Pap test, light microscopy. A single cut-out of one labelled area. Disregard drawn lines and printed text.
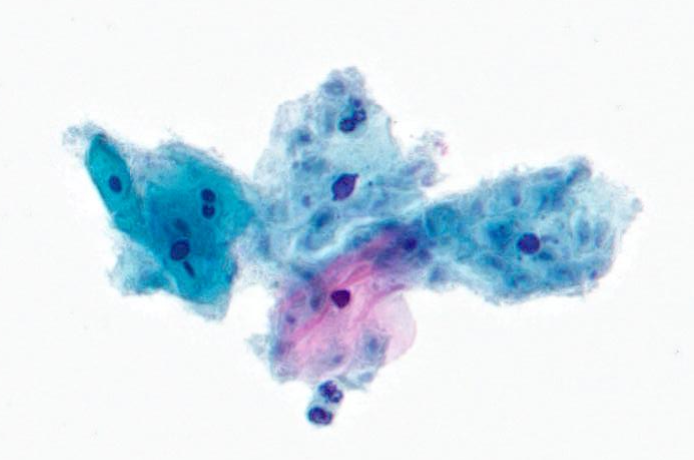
{"finding": "Trichomonas vaginalis", "category": "organism"}